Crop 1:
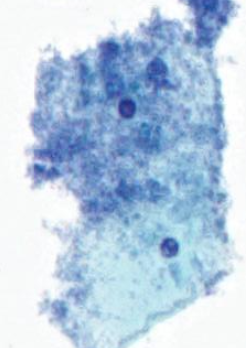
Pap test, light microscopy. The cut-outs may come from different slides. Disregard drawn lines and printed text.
Interpretation: shift in flora suggestive of bacterial vaginosis.
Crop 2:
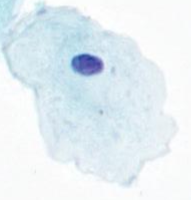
Intermediate squamous cell(s).
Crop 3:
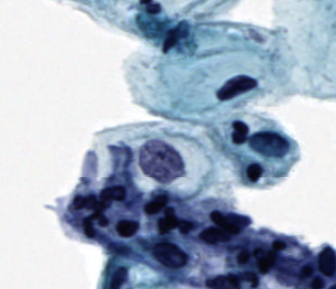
This shows atypical squamous cells of undetermined significance (ASC-US).